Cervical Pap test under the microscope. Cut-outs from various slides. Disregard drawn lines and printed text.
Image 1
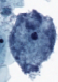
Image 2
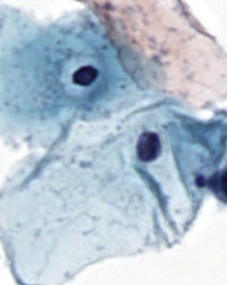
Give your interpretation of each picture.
Image 1: Gardnerella vaginalis
Image 2: intermediate squamous cell(s)